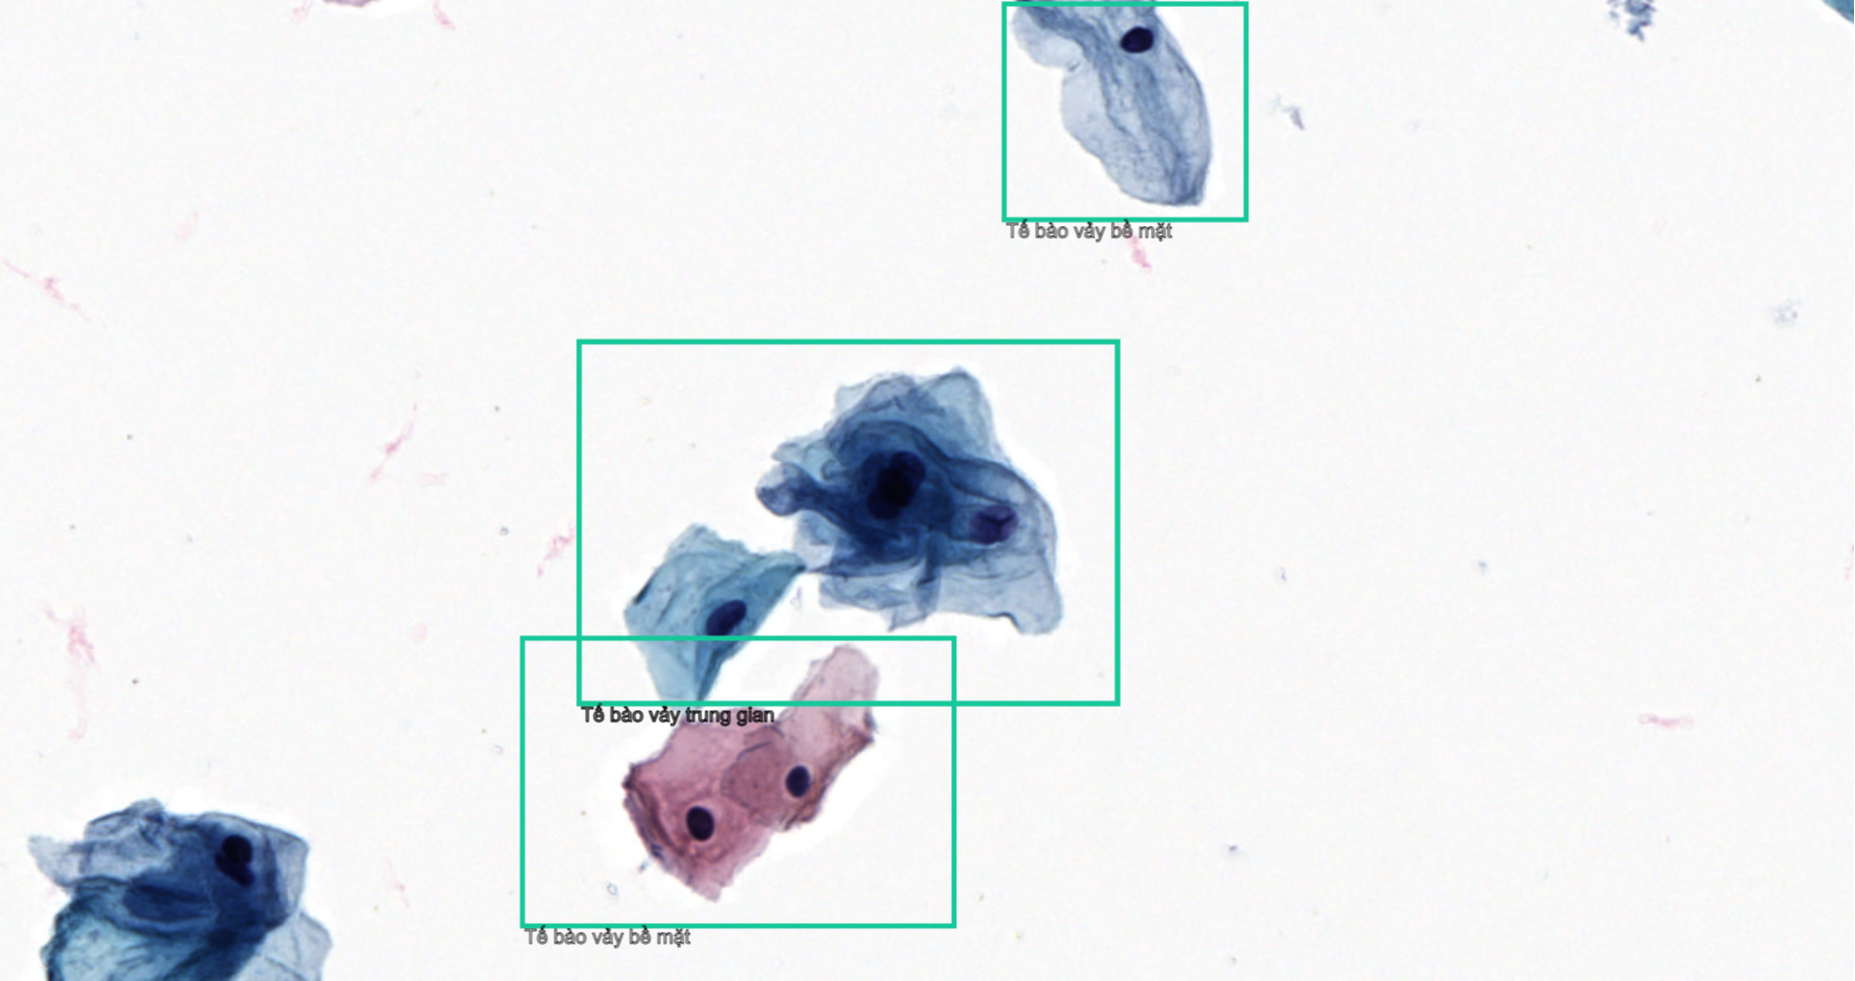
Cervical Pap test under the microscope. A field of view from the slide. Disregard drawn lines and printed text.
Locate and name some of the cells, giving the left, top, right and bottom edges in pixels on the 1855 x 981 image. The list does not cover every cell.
- left=1005, top=4, right=1247, bottom=220: superficial squamous cell(s)